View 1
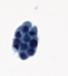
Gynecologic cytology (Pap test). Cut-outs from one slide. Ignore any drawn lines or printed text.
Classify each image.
Seen here: endocervical glandular cell(s) (category: normal cellular component).
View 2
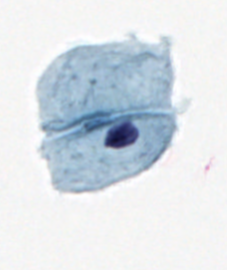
Intermediate squamous cell(s).
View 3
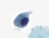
Read as squamous metaplasia.
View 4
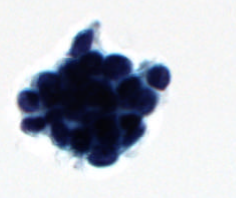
Read as endocervical glandular cell(s).
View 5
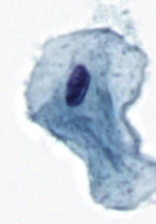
Seen here: intermediate squamous cell(s) (category: normal cellular component).
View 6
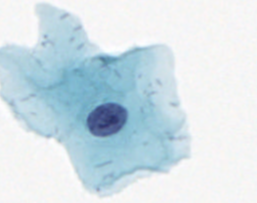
This shows intermediate squamous cell(s).